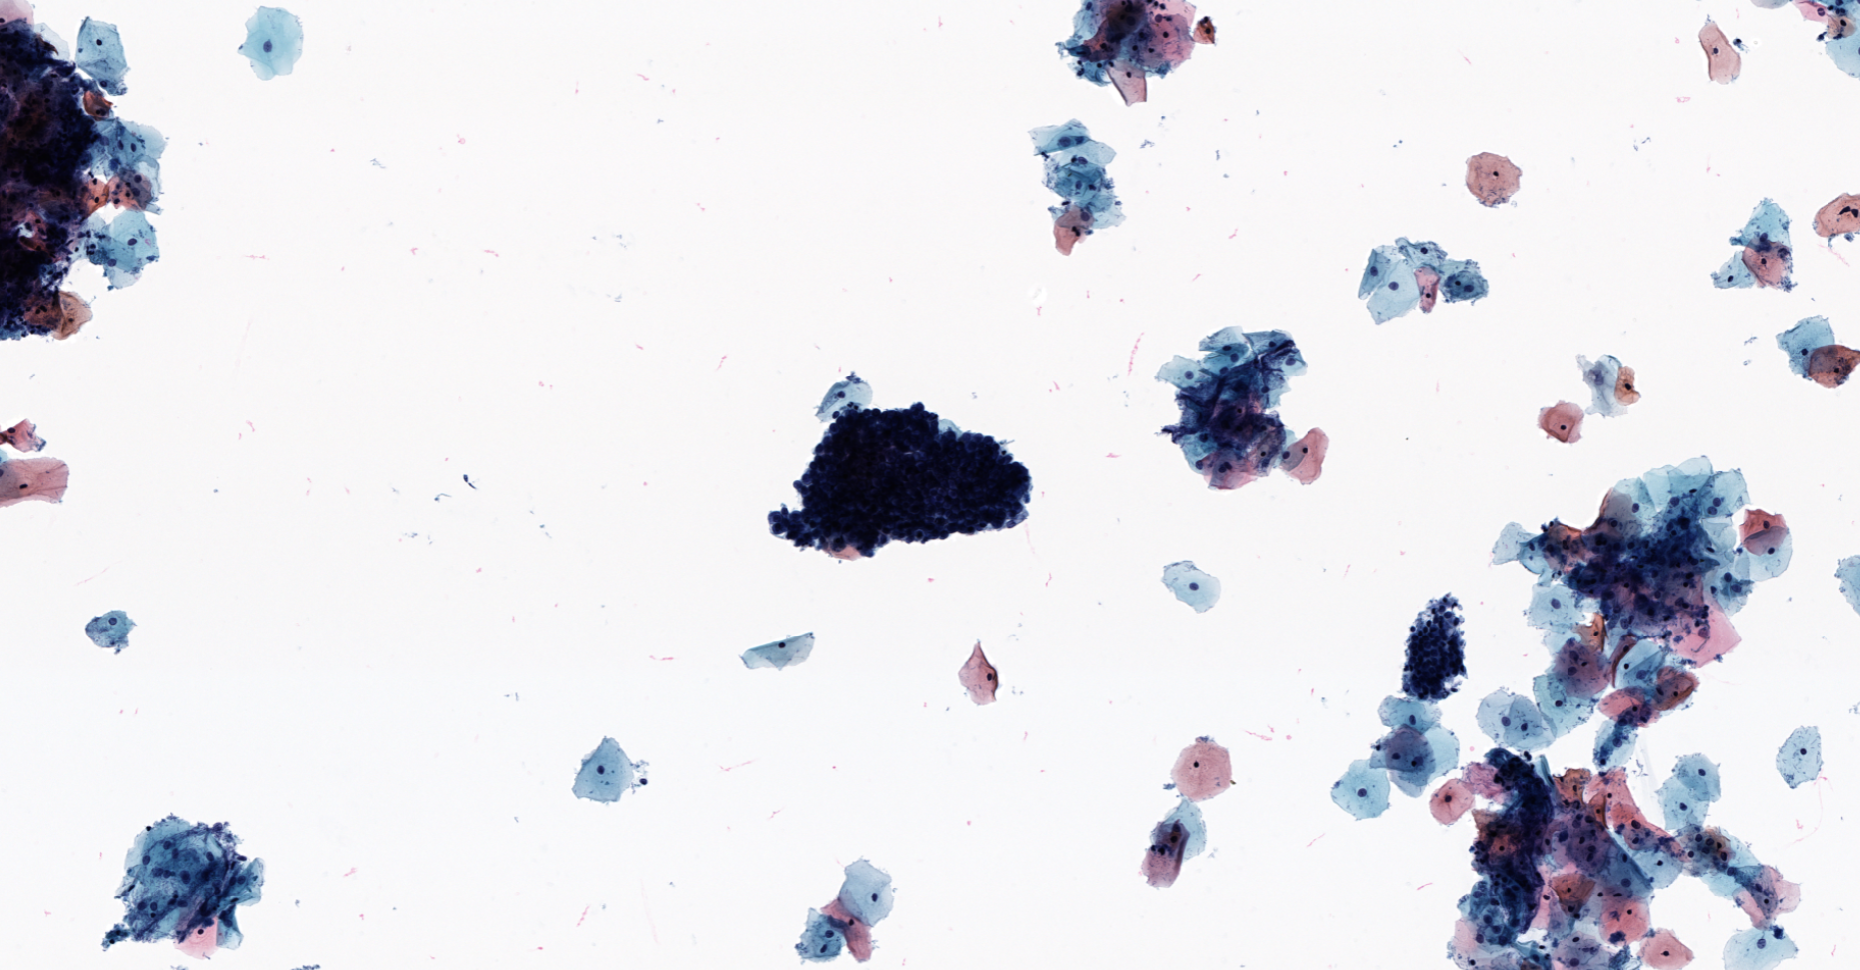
Cervical Pap test under the microscope.
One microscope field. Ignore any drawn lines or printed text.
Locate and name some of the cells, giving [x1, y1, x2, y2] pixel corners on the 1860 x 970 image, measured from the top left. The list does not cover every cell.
Endocervical cell(s) at [725, 318, 1082, 615]